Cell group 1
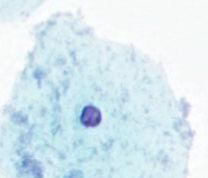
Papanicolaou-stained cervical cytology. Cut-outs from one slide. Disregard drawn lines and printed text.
This shows superficial squamous cell(s).
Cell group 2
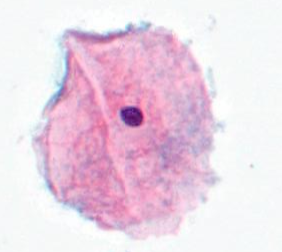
Seen here: superficial squamous cell(s) (category: normal cellular component).
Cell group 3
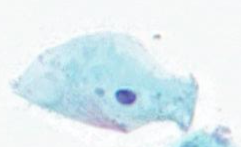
This shows superficial squamous cell(s).
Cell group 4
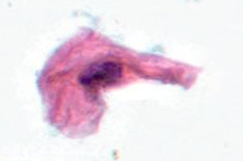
Read as superficial squamous cell(s).
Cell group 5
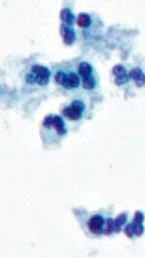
Read as polymorphonuclear neutrophil(s).
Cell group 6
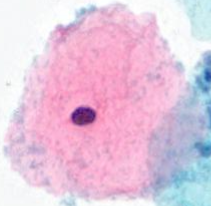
Seen here: superficial squamous cell(s) (category: normal cellular component).